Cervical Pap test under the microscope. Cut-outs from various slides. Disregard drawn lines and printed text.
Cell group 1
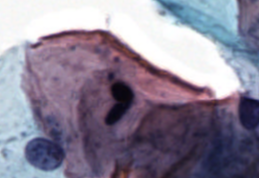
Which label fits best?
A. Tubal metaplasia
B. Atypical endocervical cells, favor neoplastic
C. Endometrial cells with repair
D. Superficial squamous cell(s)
D. Superficial squamous cell(s)
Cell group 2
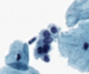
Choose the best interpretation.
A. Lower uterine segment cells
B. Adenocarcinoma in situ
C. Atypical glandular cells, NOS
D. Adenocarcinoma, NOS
C. Atypical glandular cells, NOS
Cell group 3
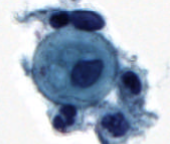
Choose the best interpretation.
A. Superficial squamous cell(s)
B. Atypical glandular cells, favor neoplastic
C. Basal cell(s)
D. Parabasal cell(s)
D. Parabasal cell(s)